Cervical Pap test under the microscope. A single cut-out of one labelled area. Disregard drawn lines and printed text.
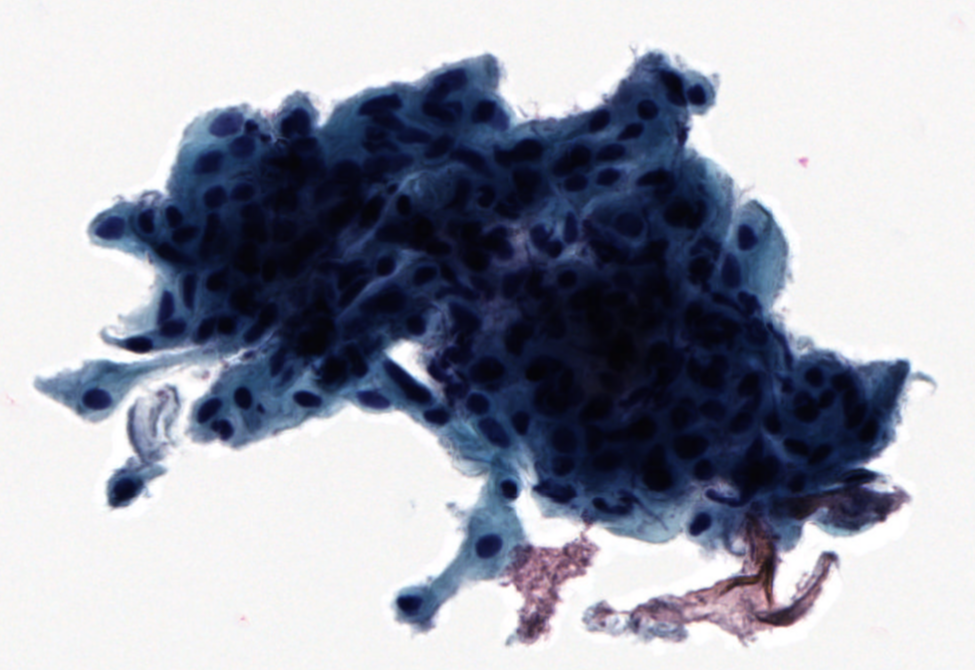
Squamous metaplasia.